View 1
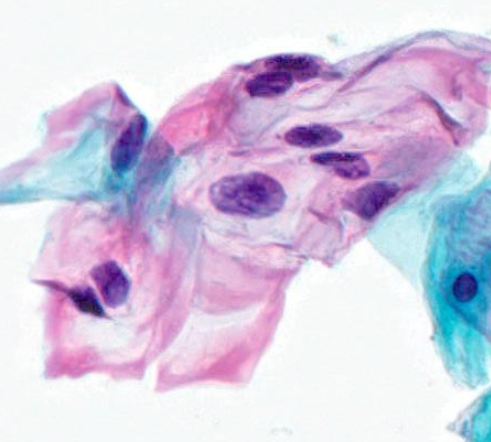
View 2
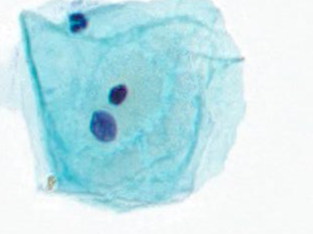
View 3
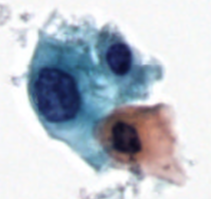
Pap test, light microscopy.
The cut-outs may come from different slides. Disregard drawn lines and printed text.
View 1: LSIL
View 2: intermediate squamous cell(s)
View 3: atypical squamous cells, cannot exclude HSIL (ASC-H)